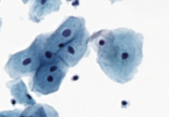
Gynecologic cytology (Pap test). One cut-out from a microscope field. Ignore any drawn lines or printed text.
Interpretation: intermediate squamous cell(s).